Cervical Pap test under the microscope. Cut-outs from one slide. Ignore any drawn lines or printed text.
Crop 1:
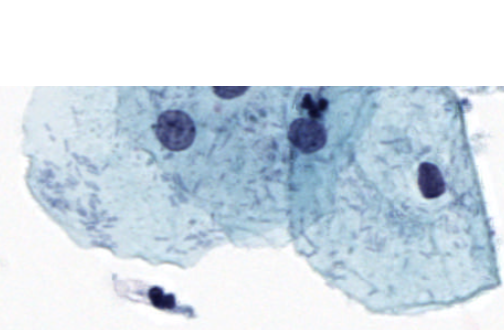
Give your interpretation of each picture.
Interpretation: intermediate squamous cell(s).
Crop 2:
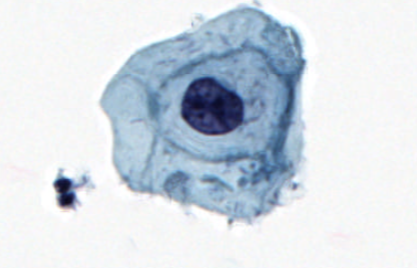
The finding here is ASC-US.
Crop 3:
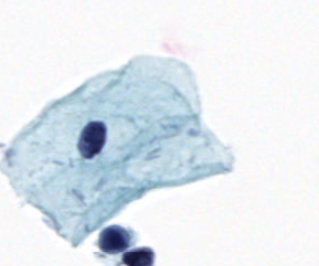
Seen here: intermediate squamous cell(s) (category: normal cellular component).
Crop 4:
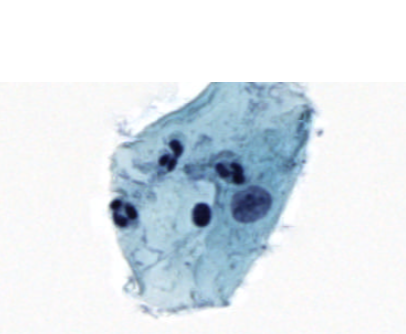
Intermediate squamous cell(s).
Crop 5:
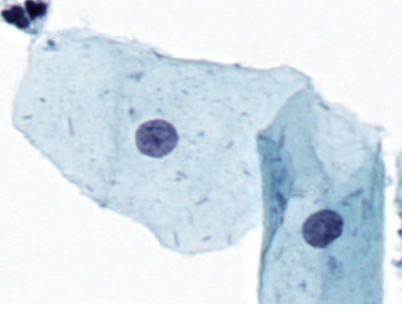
Interpretation: intermediate squamous cell(s).
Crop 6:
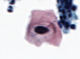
Read as low-grade squamous intraepithelial lesion (LSIL).